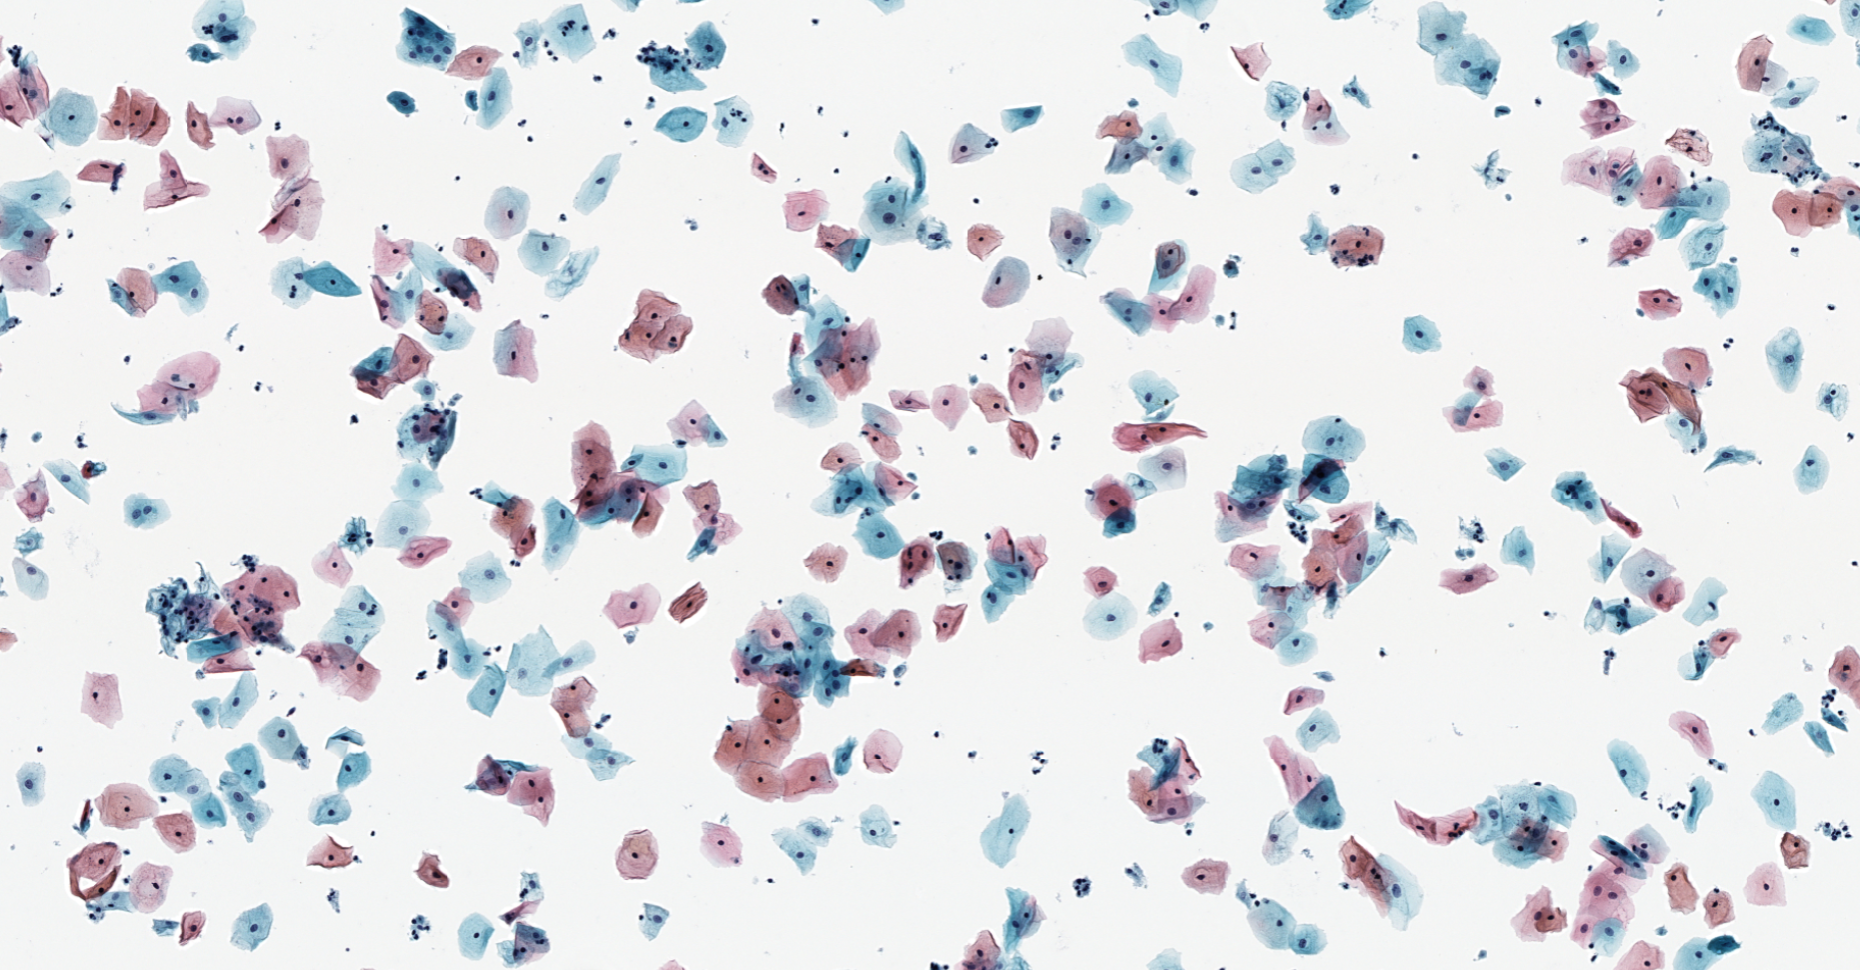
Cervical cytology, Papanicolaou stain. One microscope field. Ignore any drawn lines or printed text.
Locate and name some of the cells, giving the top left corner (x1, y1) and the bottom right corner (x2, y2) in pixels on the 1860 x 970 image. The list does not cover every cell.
Superficial squamous cell(s) at x1=812, y1=416, x2=961, y2=563